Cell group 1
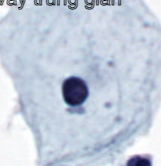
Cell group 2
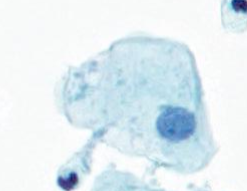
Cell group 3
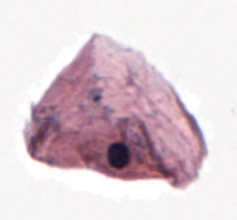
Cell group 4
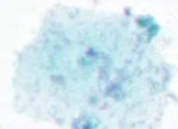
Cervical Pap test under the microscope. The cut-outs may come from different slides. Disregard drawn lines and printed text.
{"cell_group_1": "intermediate squamous cell(s)", "cell_group_2": "intermediate squamous cell(s)", "cell_group_3": "superficial squamous cell(s)", "cell_group_4": "Gardnerella vaginalis"}